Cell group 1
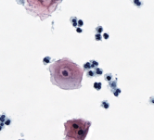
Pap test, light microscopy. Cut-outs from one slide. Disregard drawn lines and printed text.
Squamous cell(s) with a perinuclear halo.
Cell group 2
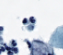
Trichomonas vaginalis.
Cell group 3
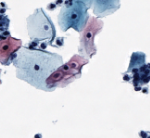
Squamous cell(s) with a perinuclear halo.
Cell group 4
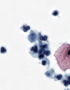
This shows Trichomonas vaginalis.
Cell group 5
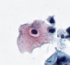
Squamous cell(s) with a perinuclear halo.
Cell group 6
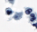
Seen here: Trichomonas vaginalis (category: organism).